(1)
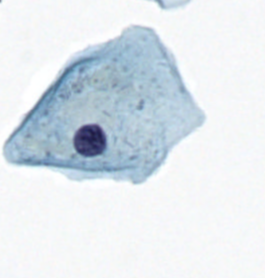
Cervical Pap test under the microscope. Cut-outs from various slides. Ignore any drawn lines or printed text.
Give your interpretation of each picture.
Intermediate squamous cell(s).
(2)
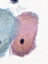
The finding here is superficial squamous cell(s).
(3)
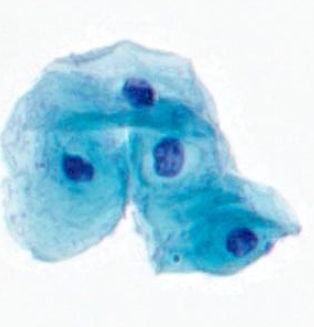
This shows squamous cell(s) with a perinuclear halo.
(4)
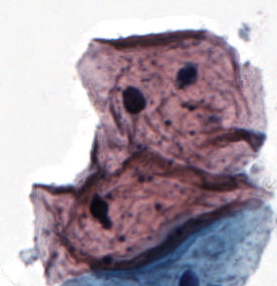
Interpretation: superficial squamous cell(s).